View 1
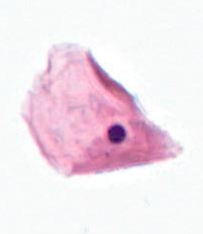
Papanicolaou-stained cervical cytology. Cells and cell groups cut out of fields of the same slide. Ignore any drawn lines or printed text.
Seen here: superficial squamous cell(s) (category: normal cellular component).
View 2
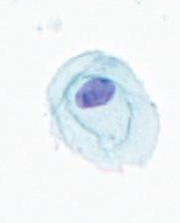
The finding here is intermediate squamous cell(s).
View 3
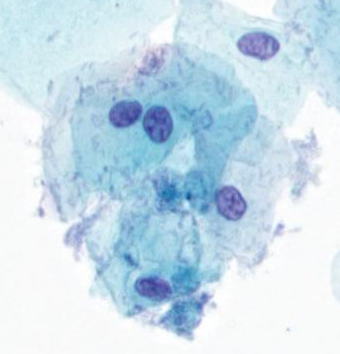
Intermediate squamous cell(s). Category: normal cellular component.
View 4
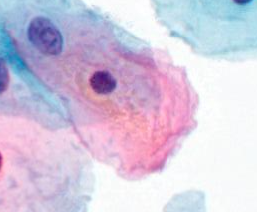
This shows superficial squamous cell(s).
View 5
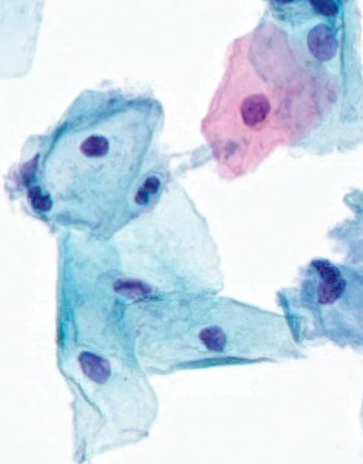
This shows intermediate squamous cell(s).